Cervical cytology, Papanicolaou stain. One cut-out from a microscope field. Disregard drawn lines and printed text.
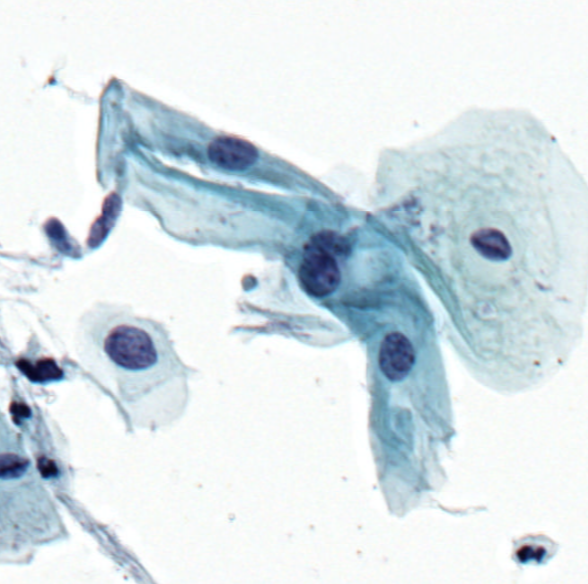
This shows intermediate squamous cell(s).